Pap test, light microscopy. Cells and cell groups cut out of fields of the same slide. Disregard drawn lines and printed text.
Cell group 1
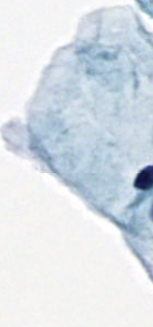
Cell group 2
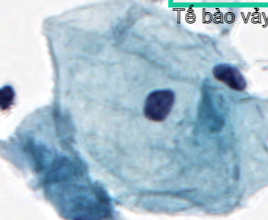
Cell group 1: superficial squamous cell(s)
Cell group 2: intermediate squamous cell(s)